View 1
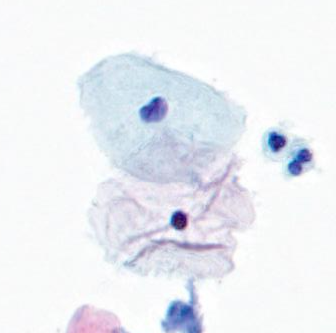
Gynecologic cytology (Pap test).
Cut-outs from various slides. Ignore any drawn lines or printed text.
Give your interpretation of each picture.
The finding here is superficial squamous cell(s).
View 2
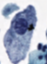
The finding here is LSIL.
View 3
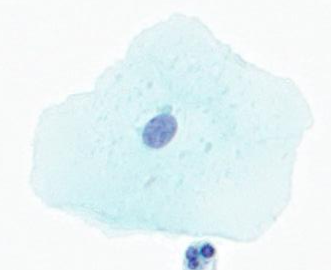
Seen here: intermediate squamous cell(s) (category: normal cellular component).
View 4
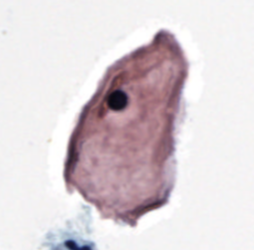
Seen here: superficial squamous cell(s) (category: normal cellular component).
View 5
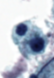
Interpretation: atypical endocervical cells, not otherwise specified.